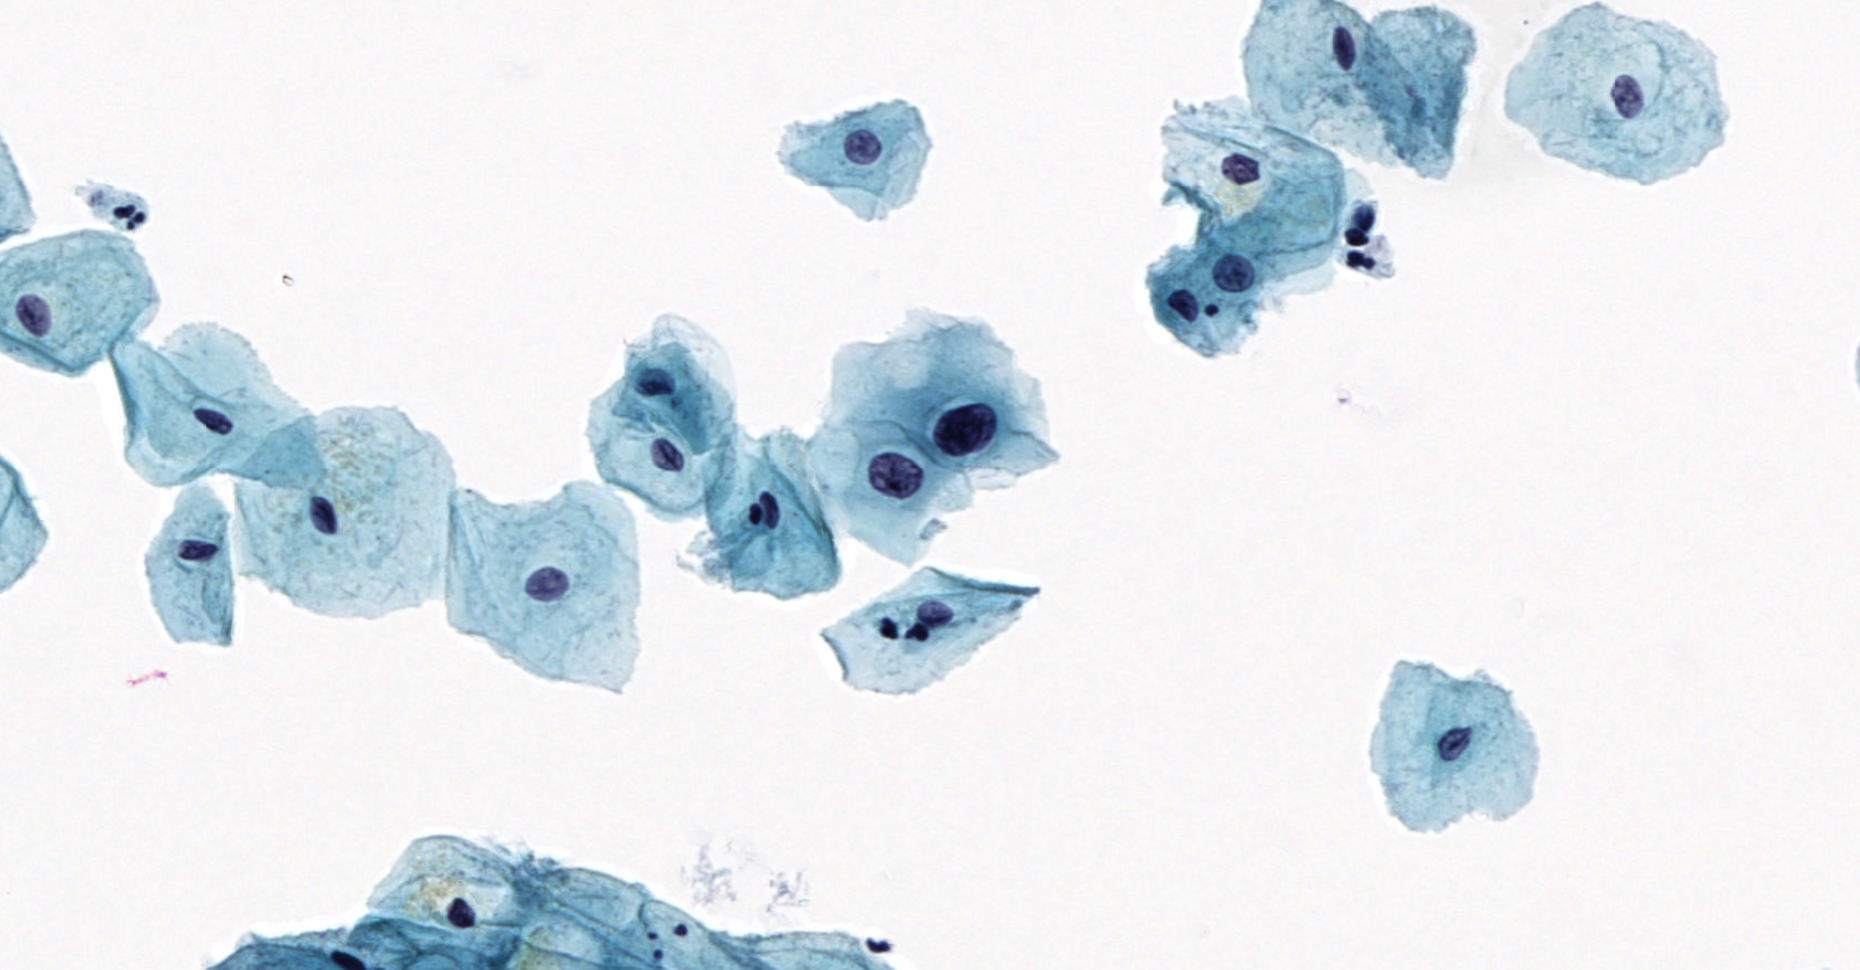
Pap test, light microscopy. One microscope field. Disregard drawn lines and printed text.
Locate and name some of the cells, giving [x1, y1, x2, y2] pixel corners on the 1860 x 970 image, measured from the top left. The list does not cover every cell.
- [339, 431, 754, 722]: intermediate squamous cell(s)
- [778, 293, 1064, 583]: ASC-US
- [1224, 608, 1635, 882]: intermediate squamous cell(s)
- [1482, 0, 1820, 305]: intermediate squamous cell(s)